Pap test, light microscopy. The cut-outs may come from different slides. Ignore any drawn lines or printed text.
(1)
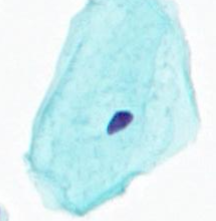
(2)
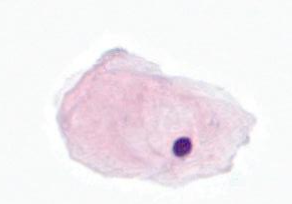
Image 1: superficial squamous cell(s)
Image 2: superficial squamous cell(s)